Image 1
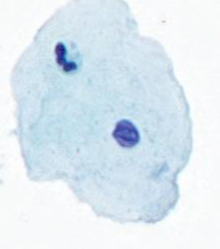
Papanicolaou-stained cervical cytology.
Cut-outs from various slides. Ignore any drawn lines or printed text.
This shows intermediate squamous cell(s).
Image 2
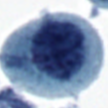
Interpretation: squamous cell(s) with repair.
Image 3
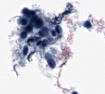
The finding here is HSIL.
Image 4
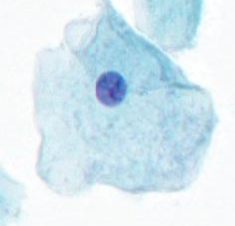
Intermediate squamous cell(s). Category: normal cellular component.